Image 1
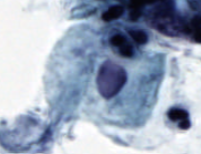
Papanicolaou-stained cervical cytology.
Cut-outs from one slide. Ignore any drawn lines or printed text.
The finding here is intermediate squamous cell(s).
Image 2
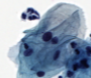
Intermediate squamous cell(s).
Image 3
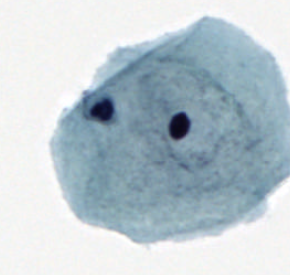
Superficial squamous cell(s). Category: normal cellular component.
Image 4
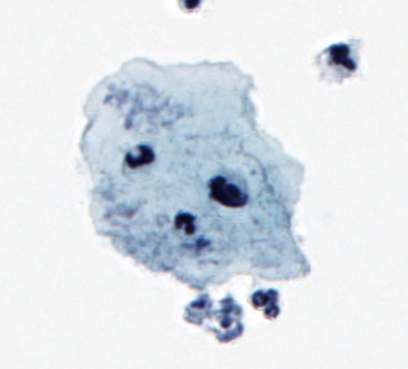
This shows intermediate squamous cell(s).